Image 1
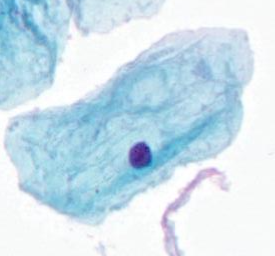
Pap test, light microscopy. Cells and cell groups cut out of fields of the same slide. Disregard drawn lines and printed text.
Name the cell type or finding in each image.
The finding here is superficial squamous cell(s).
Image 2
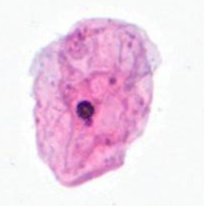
This shows superficial squamous cell(s).
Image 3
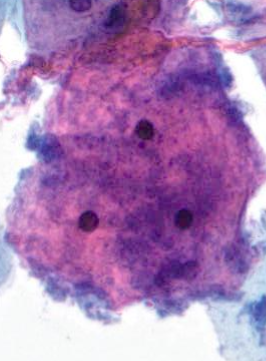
Seen here: Gardnerella vaginalis (category: organism).
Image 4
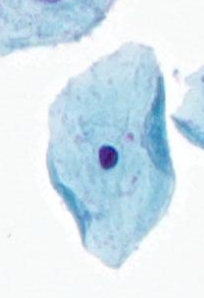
Superficial squamous cell(s).